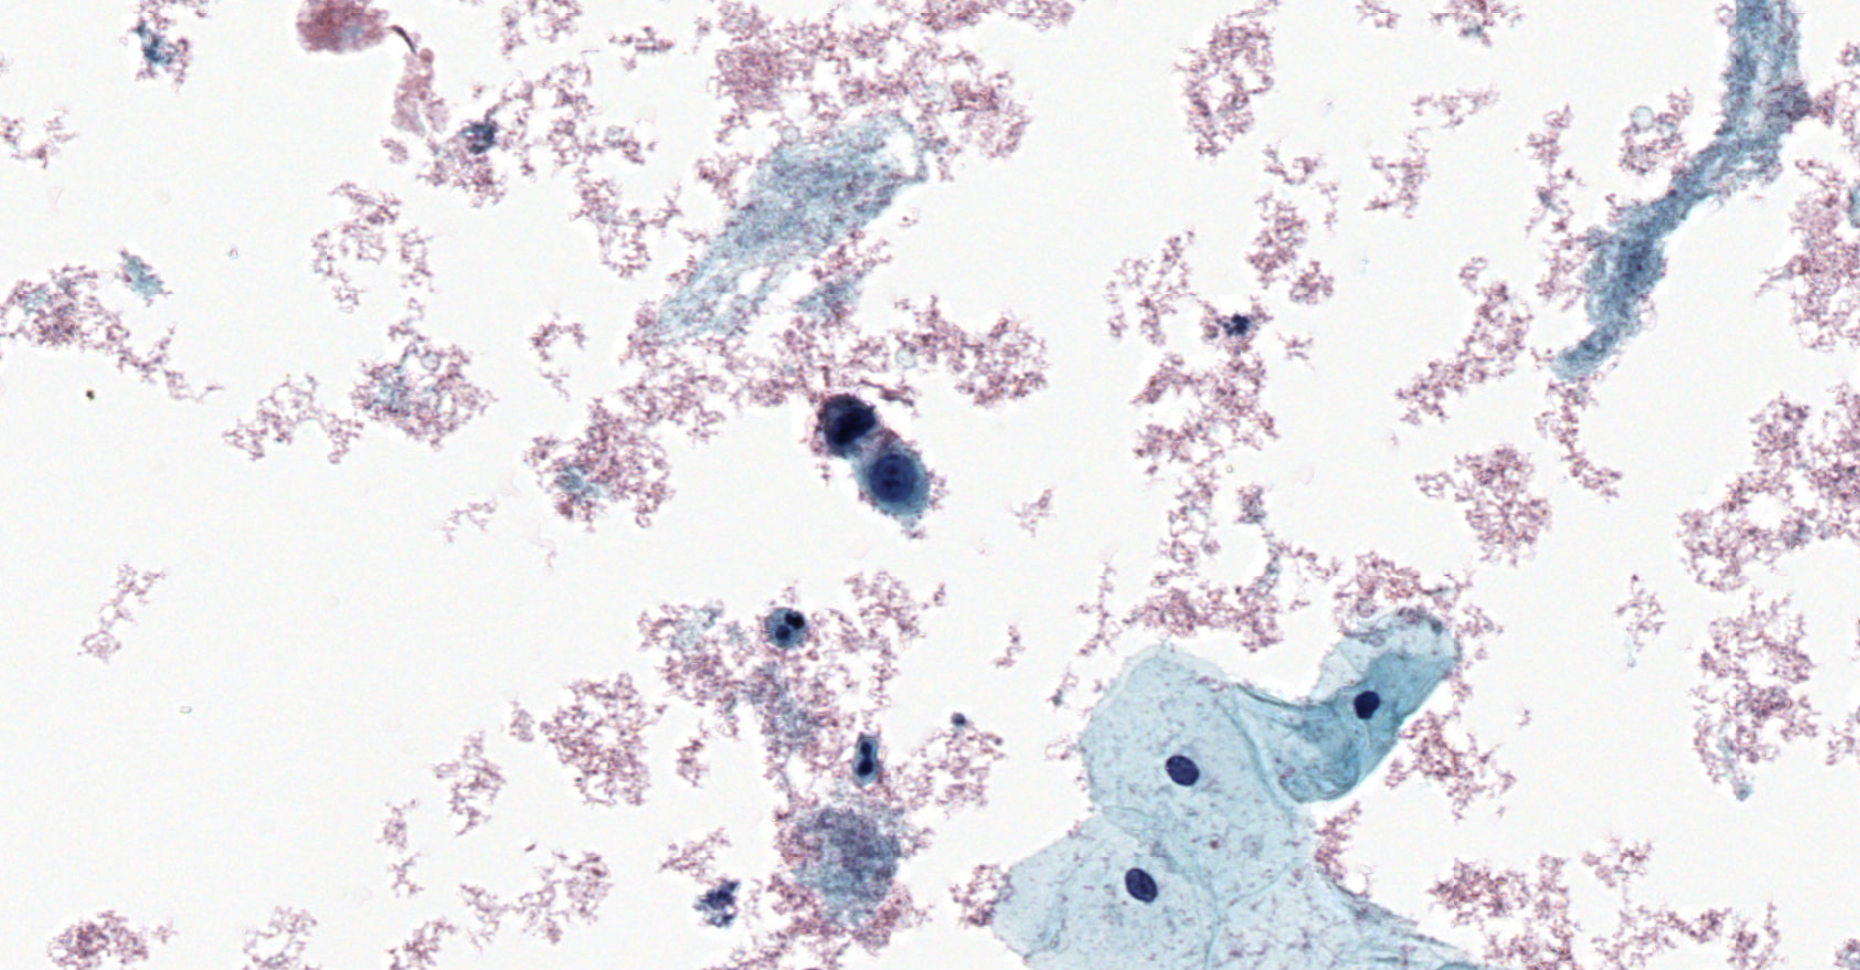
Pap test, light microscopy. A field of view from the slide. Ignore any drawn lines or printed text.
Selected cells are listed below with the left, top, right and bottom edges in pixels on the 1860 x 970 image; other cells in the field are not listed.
- left=793, top=354, right=1008, bottom=552: atypical glandular cells, NOS
- left=1010, top=602, right=1482, bottom=963: intermediate squamous cell(s)